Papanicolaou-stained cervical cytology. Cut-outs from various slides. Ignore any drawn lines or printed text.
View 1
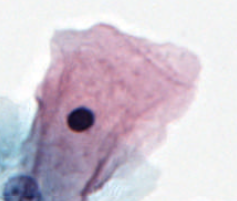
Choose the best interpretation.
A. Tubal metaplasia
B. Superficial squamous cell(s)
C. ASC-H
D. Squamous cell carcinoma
B. Superficial squamous cell(s)
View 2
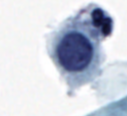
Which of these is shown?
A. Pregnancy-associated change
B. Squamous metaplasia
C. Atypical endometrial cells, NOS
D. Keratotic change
B. Squamous metaplasia
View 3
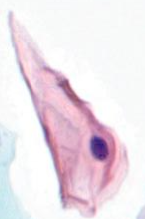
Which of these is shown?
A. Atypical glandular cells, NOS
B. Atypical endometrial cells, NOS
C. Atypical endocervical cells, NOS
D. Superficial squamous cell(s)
D. Superficial squamous cell(s)